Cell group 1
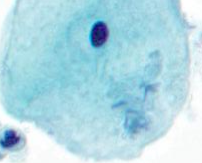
Cervical Pap test under the microscope.
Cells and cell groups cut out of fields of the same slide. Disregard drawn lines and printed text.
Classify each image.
The finding here is superficial squamous cell(s).
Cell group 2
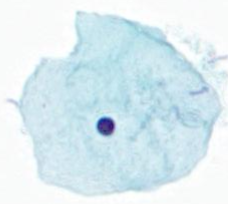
Read as superficial squamous cell(s).
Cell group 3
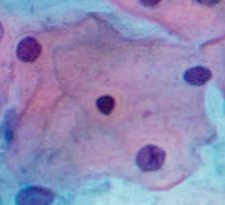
Seen here: superficial squamous cell(s) (category: normal cellular component).
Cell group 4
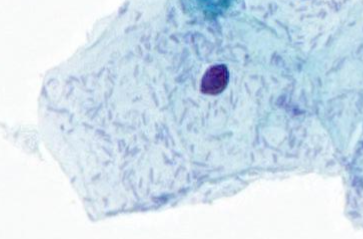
Seen here: intermediate squamous cell(s) (category: normal cellular component).
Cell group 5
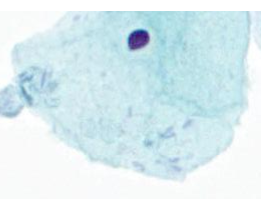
Seen here: superficial squamous cell(s) (category: normal cellular component).
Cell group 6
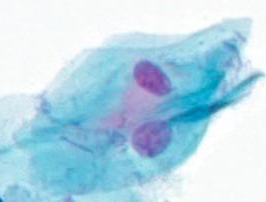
Interpretation: intermediate squamous cell(s).
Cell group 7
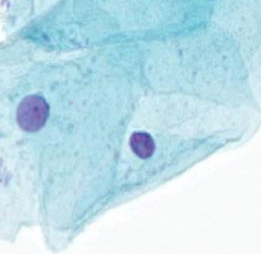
Read as superficial squamous cell(s).
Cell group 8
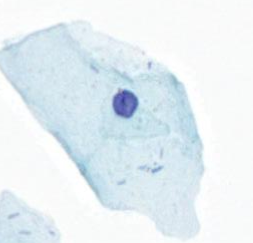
Read as intermediate squamous cell(s).